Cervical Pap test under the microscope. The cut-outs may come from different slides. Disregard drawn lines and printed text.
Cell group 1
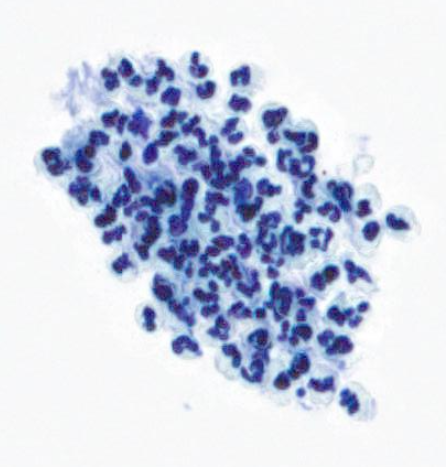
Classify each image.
This shows neutrophil(s).
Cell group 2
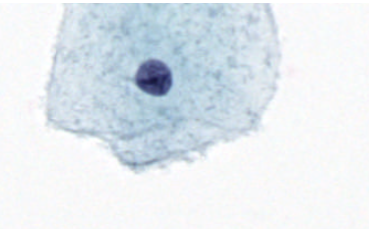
Read as intermediate squamous cell(s).
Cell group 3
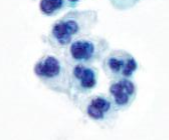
Neutrophil(s).